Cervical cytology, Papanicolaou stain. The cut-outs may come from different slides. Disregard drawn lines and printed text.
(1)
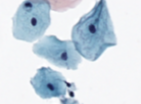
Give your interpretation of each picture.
Intermediate squamous cell(s).
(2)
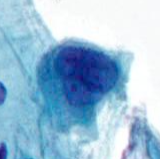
Cell(s) infected with herpes simplex virus (HSV).
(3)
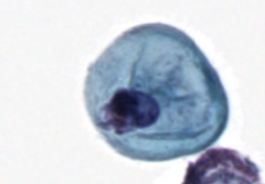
Interpretation: squamous metaplasia.
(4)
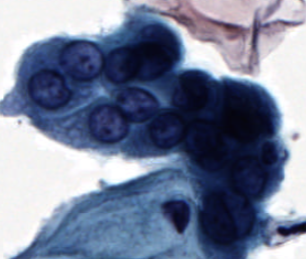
This shows high-grade squamous intraepithelial lesion (HSIL).
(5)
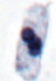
Polymorphonuclear neutrophil(s).